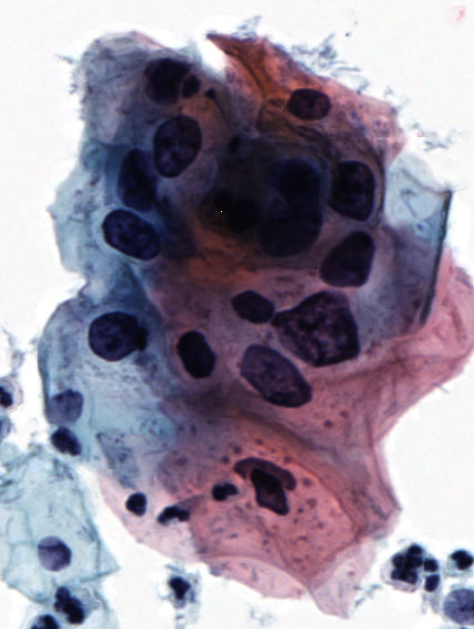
Gynecologic cytology (Pap test).
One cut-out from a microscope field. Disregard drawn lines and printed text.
Finding: low-grade squamous intraepithelial lesion (LSIL)
Category: epithelial cell abnormality, squamous